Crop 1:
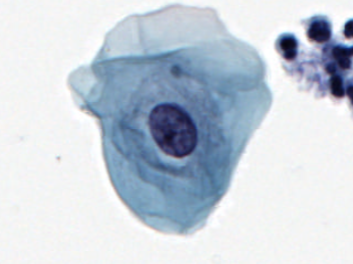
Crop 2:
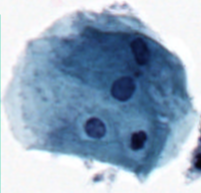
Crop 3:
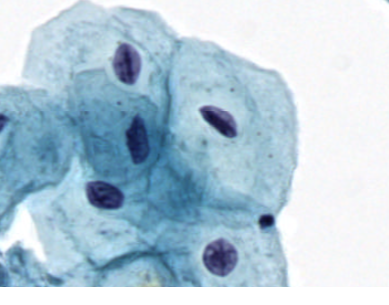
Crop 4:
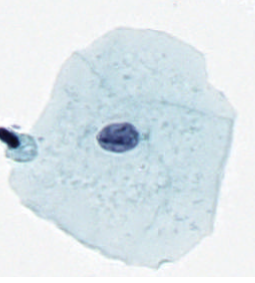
Pap test, light microscopy.
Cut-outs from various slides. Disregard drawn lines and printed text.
Crop 1: ASC-US
Crop 2: intermediate squamous cell(s)
Crop 3: intermediate squamous cell(s)
Crop 4: intermediate squamous cell(s)